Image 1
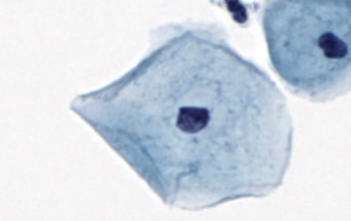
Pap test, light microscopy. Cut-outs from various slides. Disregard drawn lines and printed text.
Read as intermediate squamous cell(s).
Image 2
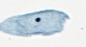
Interpretation: superficial squamous cell(s).
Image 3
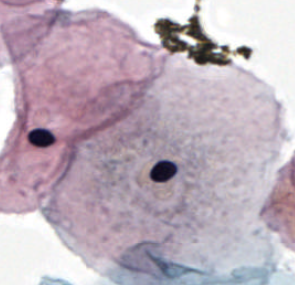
The finding here is superficial squamous cell(s).
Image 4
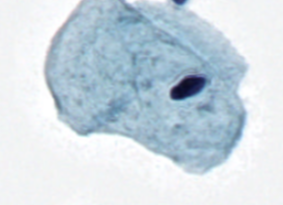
Seen here: superficial squamous cell(s) (category: normal cellular component).
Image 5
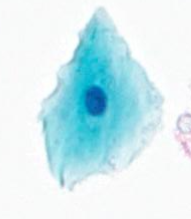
Seen here: intermediate squamous cell(s) (category: normal cellular component).
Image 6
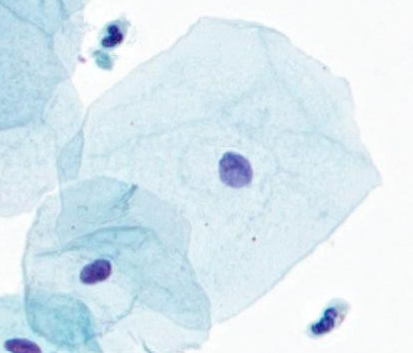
Seen here: intermediate squamous cell(s) (category: normal cellular component).
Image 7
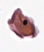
This shows superficial squamous cell(s).
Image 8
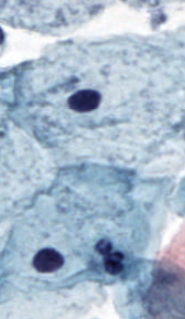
The finding here is superficial squamous cell(s).